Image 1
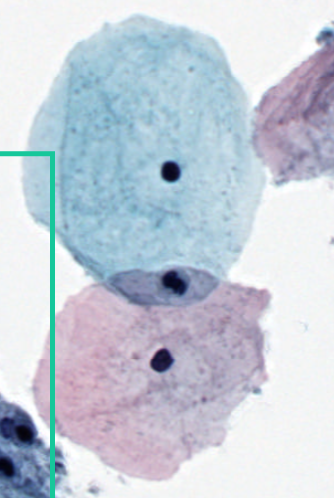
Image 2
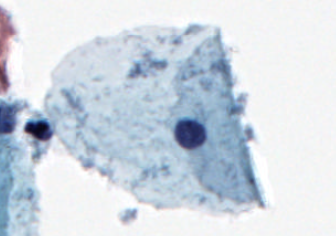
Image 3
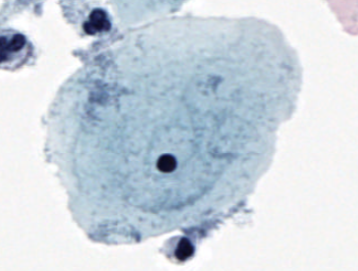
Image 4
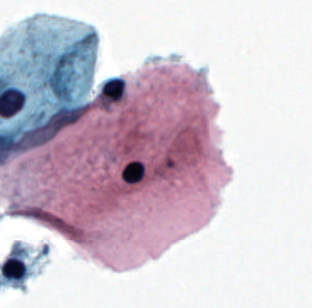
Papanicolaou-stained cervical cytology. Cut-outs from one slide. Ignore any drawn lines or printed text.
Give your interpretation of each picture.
Image 1: superficial squamous cell(s)
Image 2: superficial squamous cell(s)
Image 3: superficial squamous cell(s)
Image 4: superficial squamous cell(s)